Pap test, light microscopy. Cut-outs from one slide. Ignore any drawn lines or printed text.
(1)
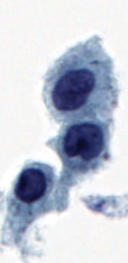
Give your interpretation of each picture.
This shows HSIL.
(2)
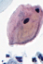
Read as superficial squamous cell(s).
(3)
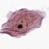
This shows superficial squamous cell(s).
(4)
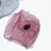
The finding here is superficial squamous cell(s).
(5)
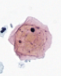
This shows superficial squamous cell(s).